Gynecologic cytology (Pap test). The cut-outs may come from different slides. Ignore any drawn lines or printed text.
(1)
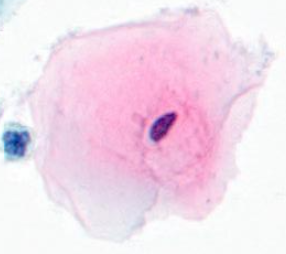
Finding: superficial squamous cell(s)
Category: normal cellular component
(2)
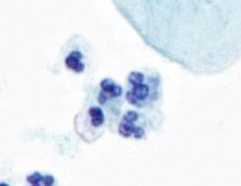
Finding: neutrophil(s)